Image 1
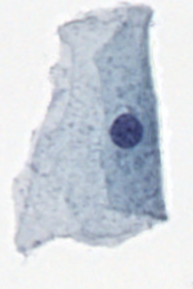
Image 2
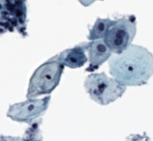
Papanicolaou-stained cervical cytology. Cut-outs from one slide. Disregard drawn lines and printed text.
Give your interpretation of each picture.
Image 1: intermediate squamous cell(s)
Image 2: ASC-US